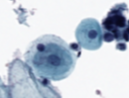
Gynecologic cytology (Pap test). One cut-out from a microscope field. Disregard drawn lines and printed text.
The finding here is intermediate squamous cell(s).